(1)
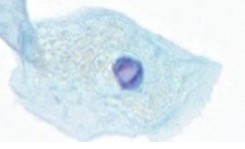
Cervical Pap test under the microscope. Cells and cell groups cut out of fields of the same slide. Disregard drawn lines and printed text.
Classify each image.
Seen here: intermediate squamous cell(s) (category: normal cellular component).
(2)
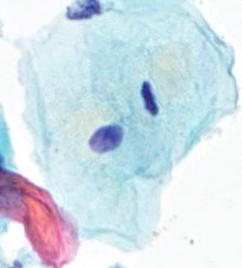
Intermediate squamous cell(s).
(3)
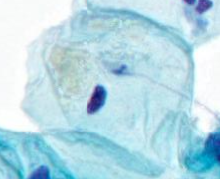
This shows superficial squamous cell(s).
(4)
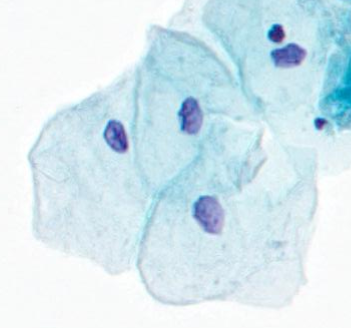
Read as intermediate squamous cell(s).